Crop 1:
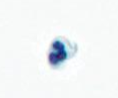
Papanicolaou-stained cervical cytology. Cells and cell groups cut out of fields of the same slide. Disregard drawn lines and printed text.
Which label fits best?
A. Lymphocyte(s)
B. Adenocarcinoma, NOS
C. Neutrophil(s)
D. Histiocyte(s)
C. Neutrophil(s)
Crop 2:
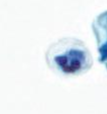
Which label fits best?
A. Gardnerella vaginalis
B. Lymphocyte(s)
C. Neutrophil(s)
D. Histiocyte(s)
C. Neutrophil(s)
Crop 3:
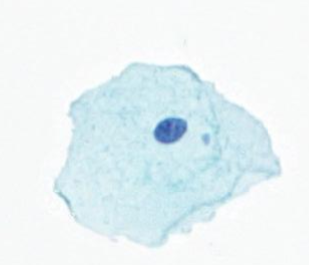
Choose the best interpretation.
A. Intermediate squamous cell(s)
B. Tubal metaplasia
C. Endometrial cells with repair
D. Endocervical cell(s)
A. Intermediate squamous cell(s)